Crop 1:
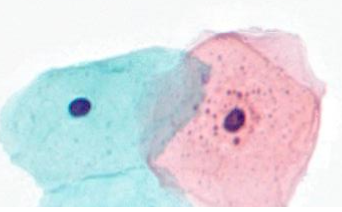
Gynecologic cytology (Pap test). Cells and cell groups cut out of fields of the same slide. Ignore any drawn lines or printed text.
Superficial squamous cell(s).
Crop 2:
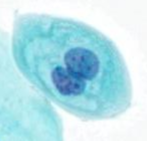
Seen here: low-grade squamous intraepithelial lesion (LSIL) (category: epithelial cell abnormality, squamous).
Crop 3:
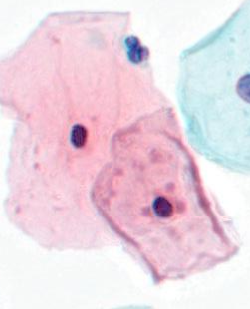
Superficial squamous cell(s). Category: normal cellular component.
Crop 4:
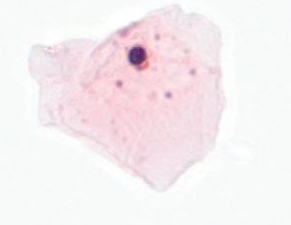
Superficial squamous cell(s). Category: normal cellular component.
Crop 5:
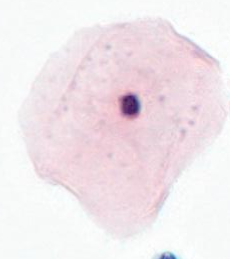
Read as superficial squamous cell(s).
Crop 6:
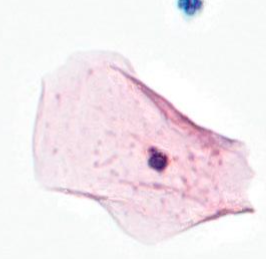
The finding here is superficial squamous cell(s).
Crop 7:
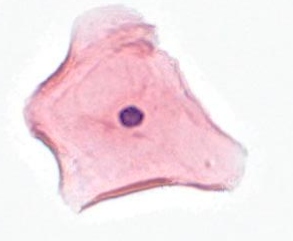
The finding here is superficial squamous cell(s).
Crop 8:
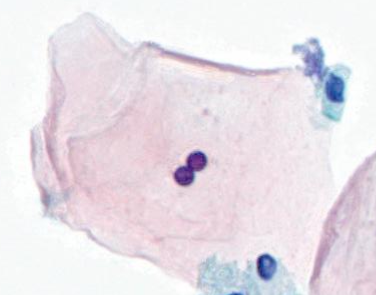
Superficial squamous cell(s).